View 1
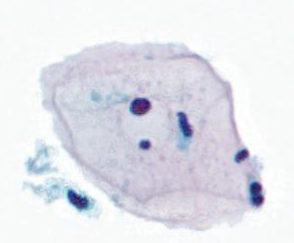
Cervical Pap test under the microscope.
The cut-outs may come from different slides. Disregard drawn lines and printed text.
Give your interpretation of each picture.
Superficial squamous cell(s).
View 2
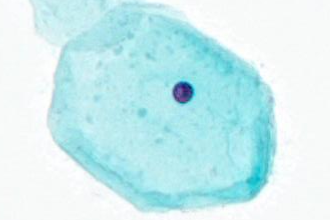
Seen here: superficial squamous cell(s) (category: normal cellular component).
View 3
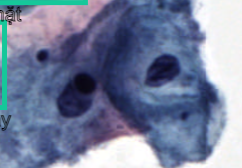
This shows ASC-US.